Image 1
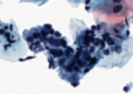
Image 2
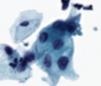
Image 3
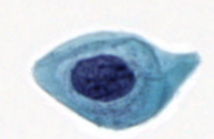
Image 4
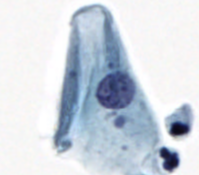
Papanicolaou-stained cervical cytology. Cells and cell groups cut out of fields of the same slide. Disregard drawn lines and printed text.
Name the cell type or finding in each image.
Image 1: endocervical cell(s)
Image 2: atypical squamous cells, cannot exclude HSIL (ASC-H)
Image 3: LSIL
Image 4: ASC-US